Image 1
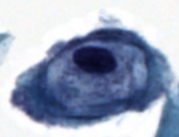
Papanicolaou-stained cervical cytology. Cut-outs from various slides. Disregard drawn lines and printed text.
Finding: intermediate squamous cell(s)
Category: normal cellular component
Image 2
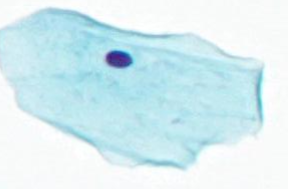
Finding: superficial squamous cell(s)
Category: normal cellular component
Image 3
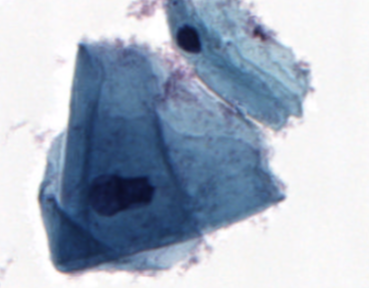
Finding: intermediate squamous cell(s)
Category: normal cellular component
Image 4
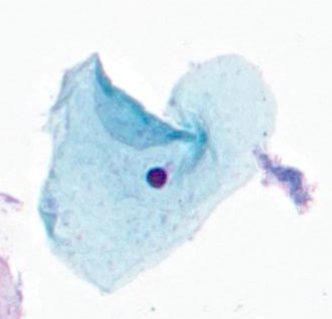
Finding: superficial squamous cell(s)
Category: normal cellular component
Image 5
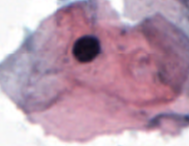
Finding: superficial squamous cell(s)
Category: normal cellular component